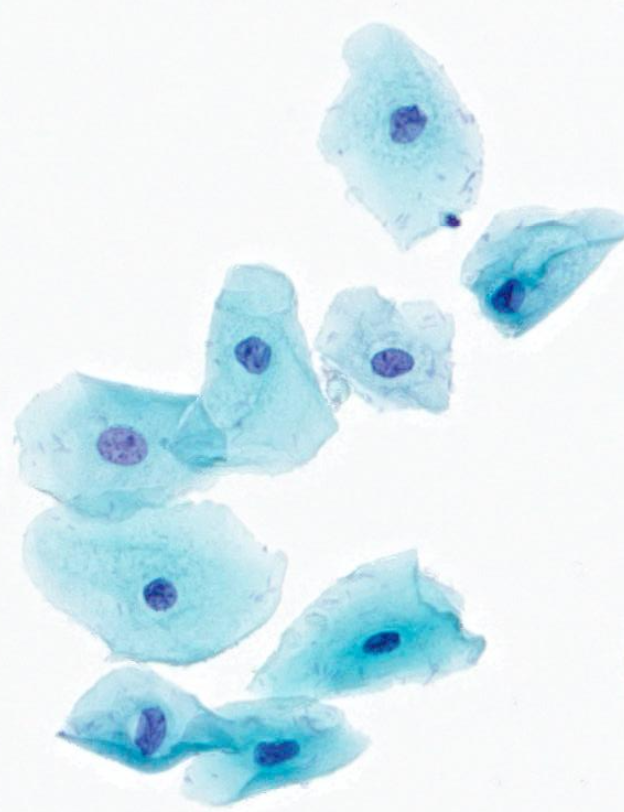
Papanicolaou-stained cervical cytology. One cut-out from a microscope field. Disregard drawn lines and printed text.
Read as intermediate squamous cell(s).